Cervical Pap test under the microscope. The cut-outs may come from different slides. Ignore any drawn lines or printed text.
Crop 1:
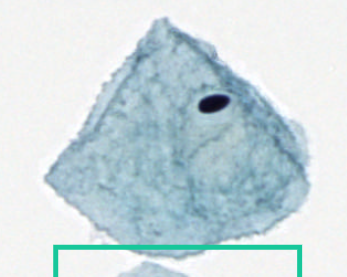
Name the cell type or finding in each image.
This shows intermediate squamous cell(s).
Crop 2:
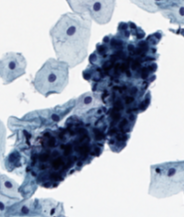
Parabasal cell(s). Category: normal cellular component.